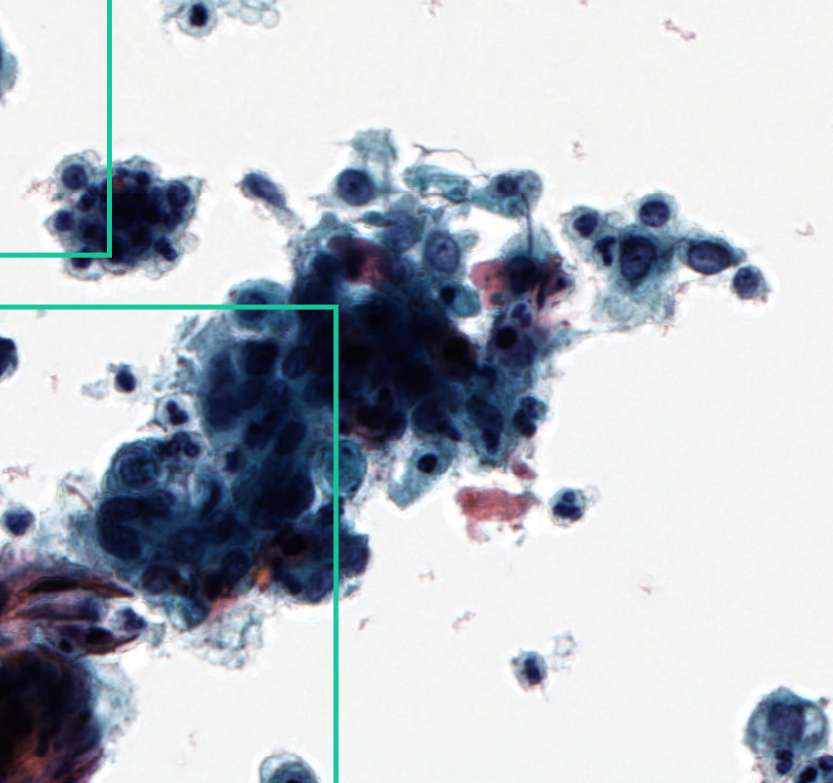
Cervical cytology, Papanicolaou stain.
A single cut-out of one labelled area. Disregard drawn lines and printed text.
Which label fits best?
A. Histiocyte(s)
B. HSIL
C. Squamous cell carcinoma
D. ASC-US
C. Squamous cell carcinoma